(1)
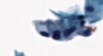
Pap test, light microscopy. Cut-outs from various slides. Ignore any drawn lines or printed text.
{"finding": "endocervical cell(s)", "category": "normal cellular component"}
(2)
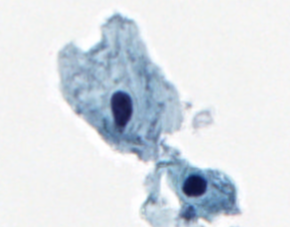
{"finding": "intermediate squamous cell(s)", "category": "normal cellular component"}
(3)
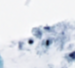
{"finding": "Trichomonas vaginalis", "category": "organism"}
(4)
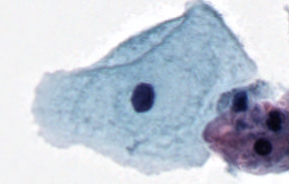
{"finding": "superficial squamous cell(s)", "category": "normal cellular component"}
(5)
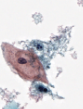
{"finding": "squamous cell(s) with repair", "category": "non-neoplastic finding"}